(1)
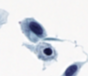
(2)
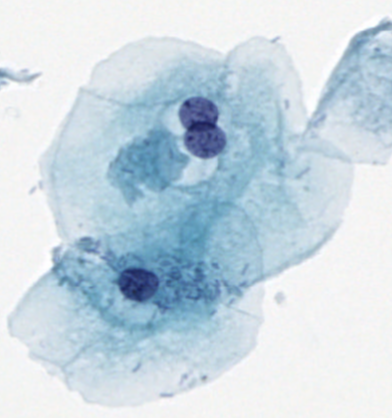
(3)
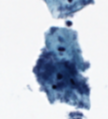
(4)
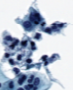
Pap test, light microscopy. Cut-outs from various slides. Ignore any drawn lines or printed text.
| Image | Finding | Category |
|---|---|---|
| 1 | atypical squamous cells, cannot exclude HSIL (ASC-H) | epithelial cell abnormality, squamous |
| 2 | intermediate squamous cell(s) | normal cellular component |
| 3 | Gardnerella vaginalis (shift in flora suggestive of bacterial vaginosis) | organism |
| 4 | neutrophil(s) | - |